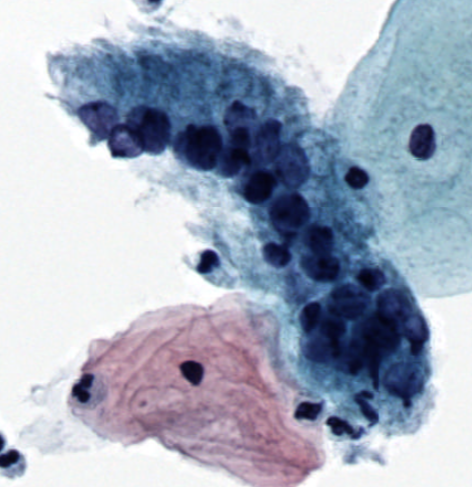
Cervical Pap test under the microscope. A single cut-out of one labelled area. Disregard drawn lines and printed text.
Seen here: endocervical cell(s) (category: normal cellular component).